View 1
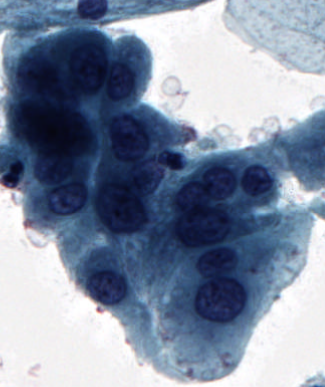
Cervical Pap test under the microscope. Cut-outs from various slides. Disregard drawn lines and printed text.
Read as atypical squamous cells of undetermined significance (ASC-US).
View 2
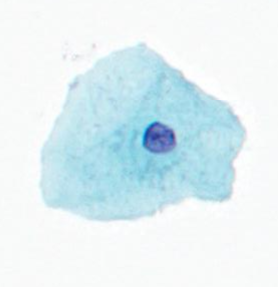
The finding here is intermediate squamous cell(s).
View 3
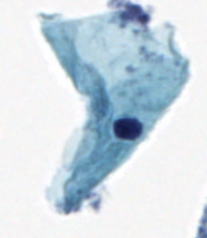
Seen here: superficial squamous cell(s) (category: normal cellular component).